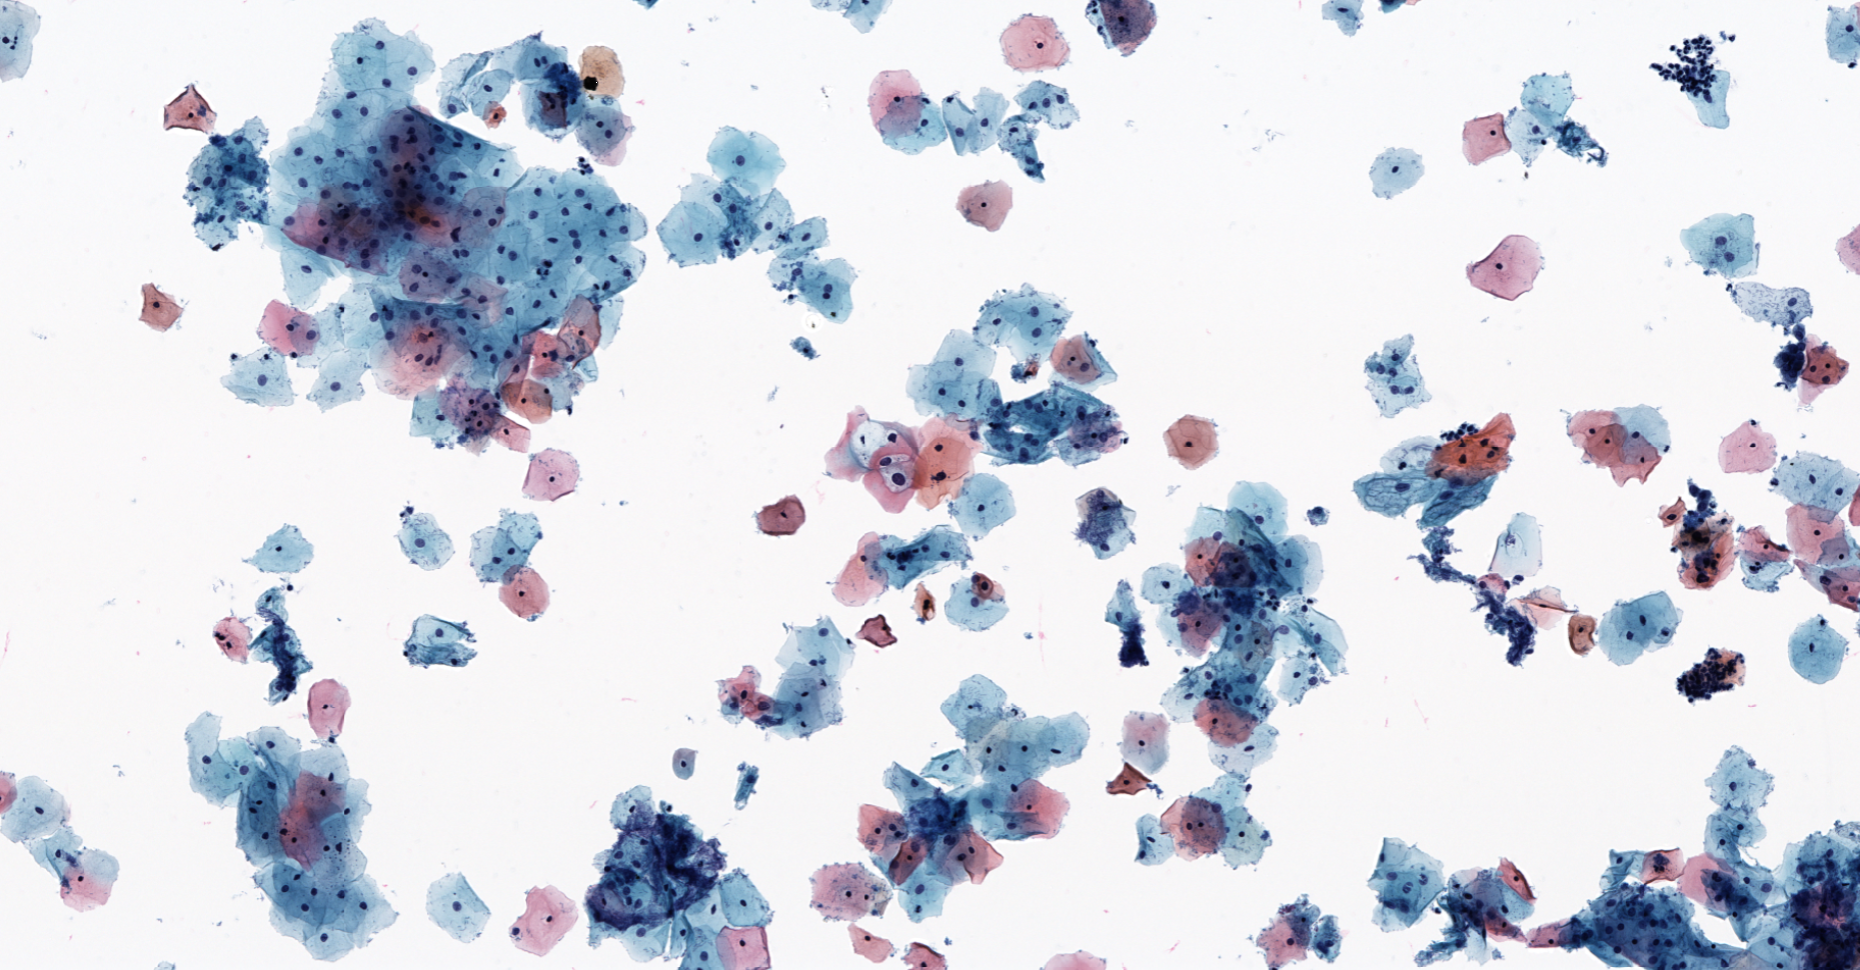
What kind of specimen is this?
Gynecologic cytology (Pap test).
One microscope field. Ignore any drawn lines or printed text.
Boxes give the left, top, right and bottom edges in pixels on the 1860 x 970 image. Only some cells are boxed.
1. LSIL: left=815, top=392, right=940, bottom=519